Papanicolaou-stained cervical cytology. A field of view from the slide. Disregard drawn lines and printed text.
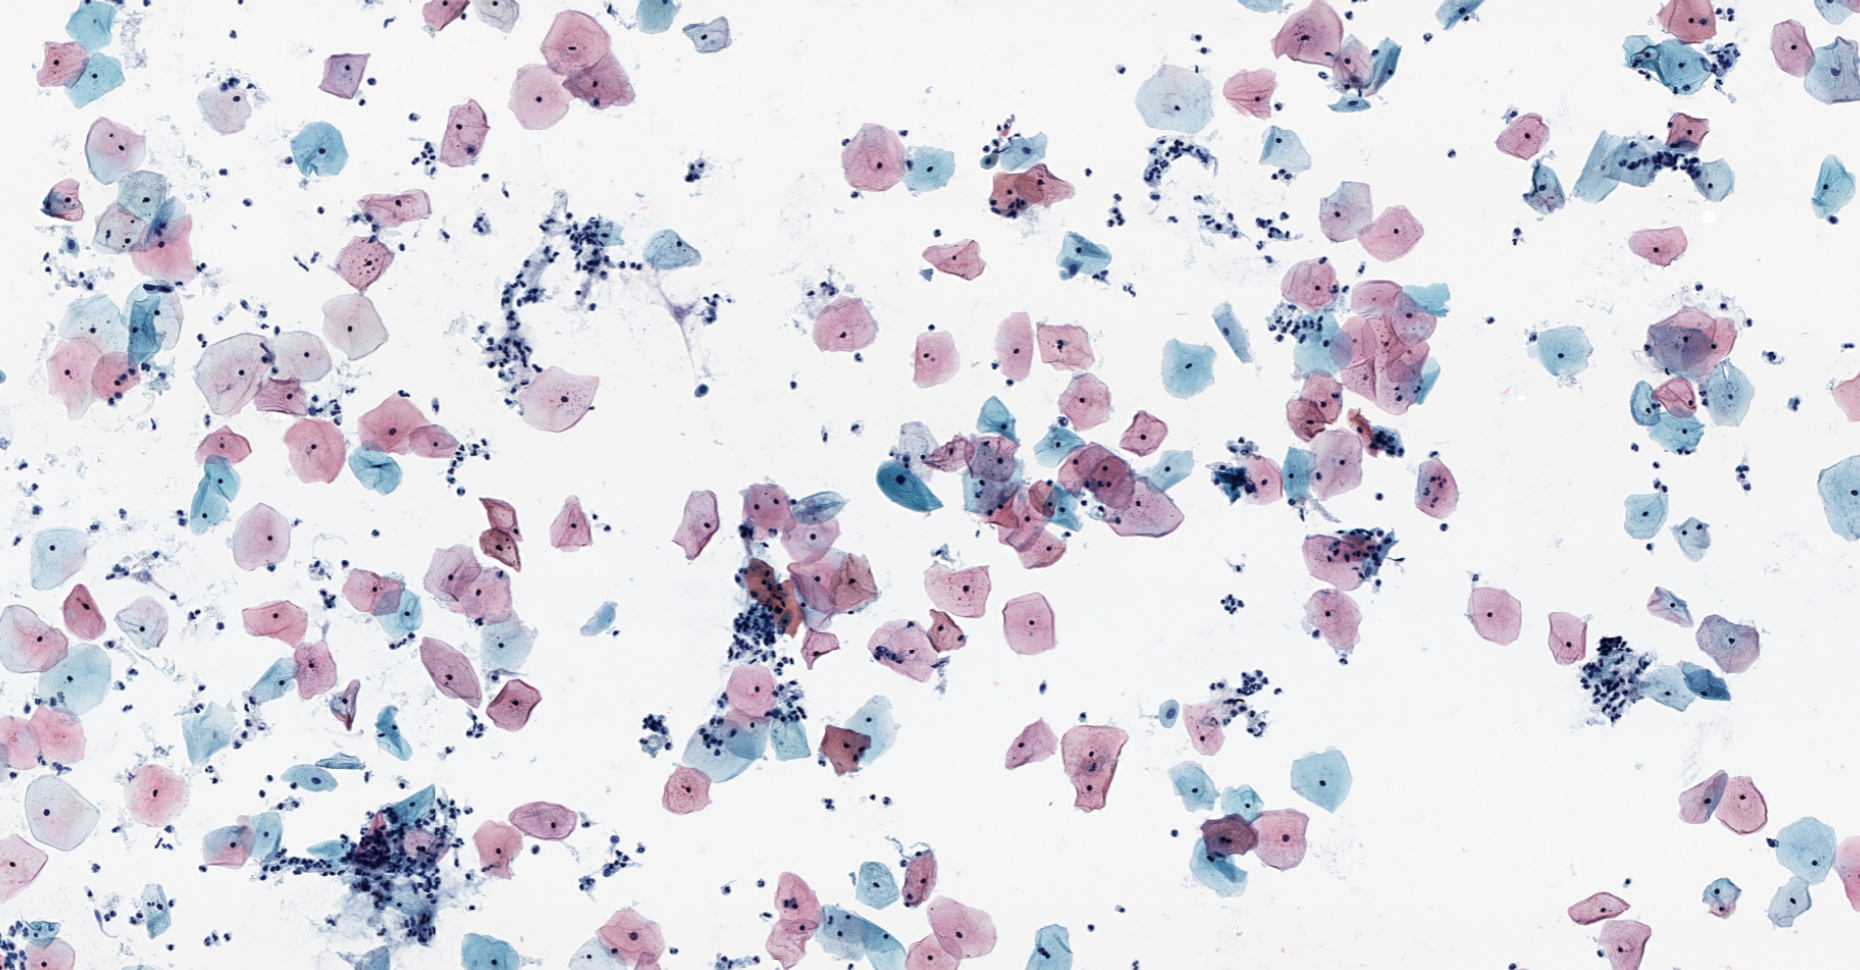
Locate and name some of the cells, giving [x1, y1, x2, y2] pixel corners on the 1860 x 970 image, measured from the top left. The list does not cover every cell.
1. Neutrophil(s): [253, 751, 323, 847]
2. Neutrophil(s): [426, 431, 509, 519]
3. Neutrophil(s): [448, 182, 661, 404]
4. Neutrophil(s): [568, 864, 601, 901]
5. Neutrophil(s): [669, 141, 732, 204]
6. Neutrophil(s): [715, 853, 769, 904]
7. Neutrophil(s): [1565, 626, 1674, 731]